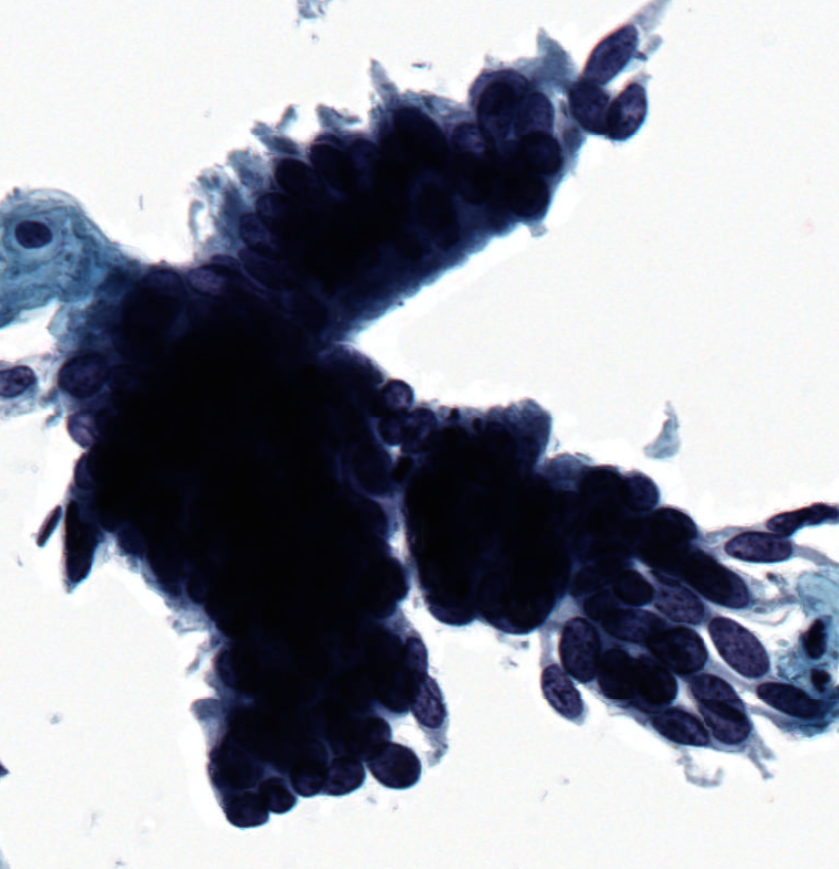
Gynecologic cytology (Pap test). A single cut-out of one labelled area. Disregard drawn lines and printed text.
Adenocarcinoma, not otherwise specified.